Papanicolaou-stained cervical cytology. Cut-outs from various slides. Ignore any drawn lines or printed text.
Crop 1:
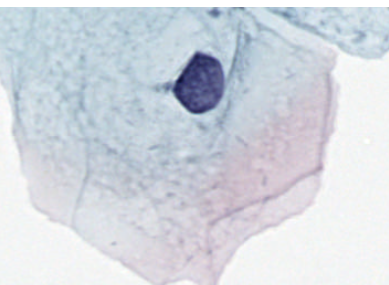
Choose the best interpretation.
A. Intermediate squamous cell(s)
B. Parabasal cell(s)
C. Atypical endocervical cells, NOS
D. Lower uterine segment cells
A. Intermediate squamous cell(s)
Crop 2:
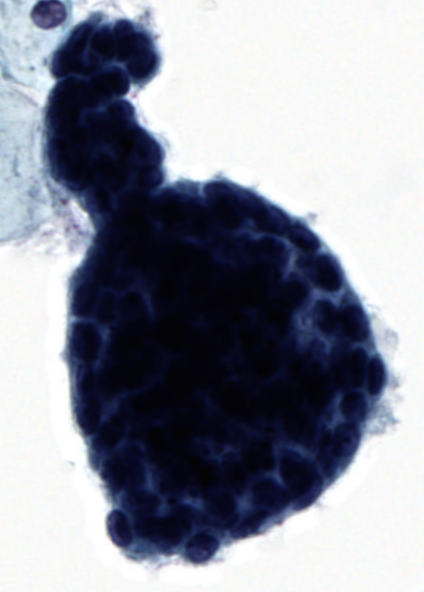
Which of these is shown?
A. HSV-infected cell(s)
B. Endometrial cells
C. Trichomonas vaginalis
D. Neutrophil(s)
B. Endometrial cells